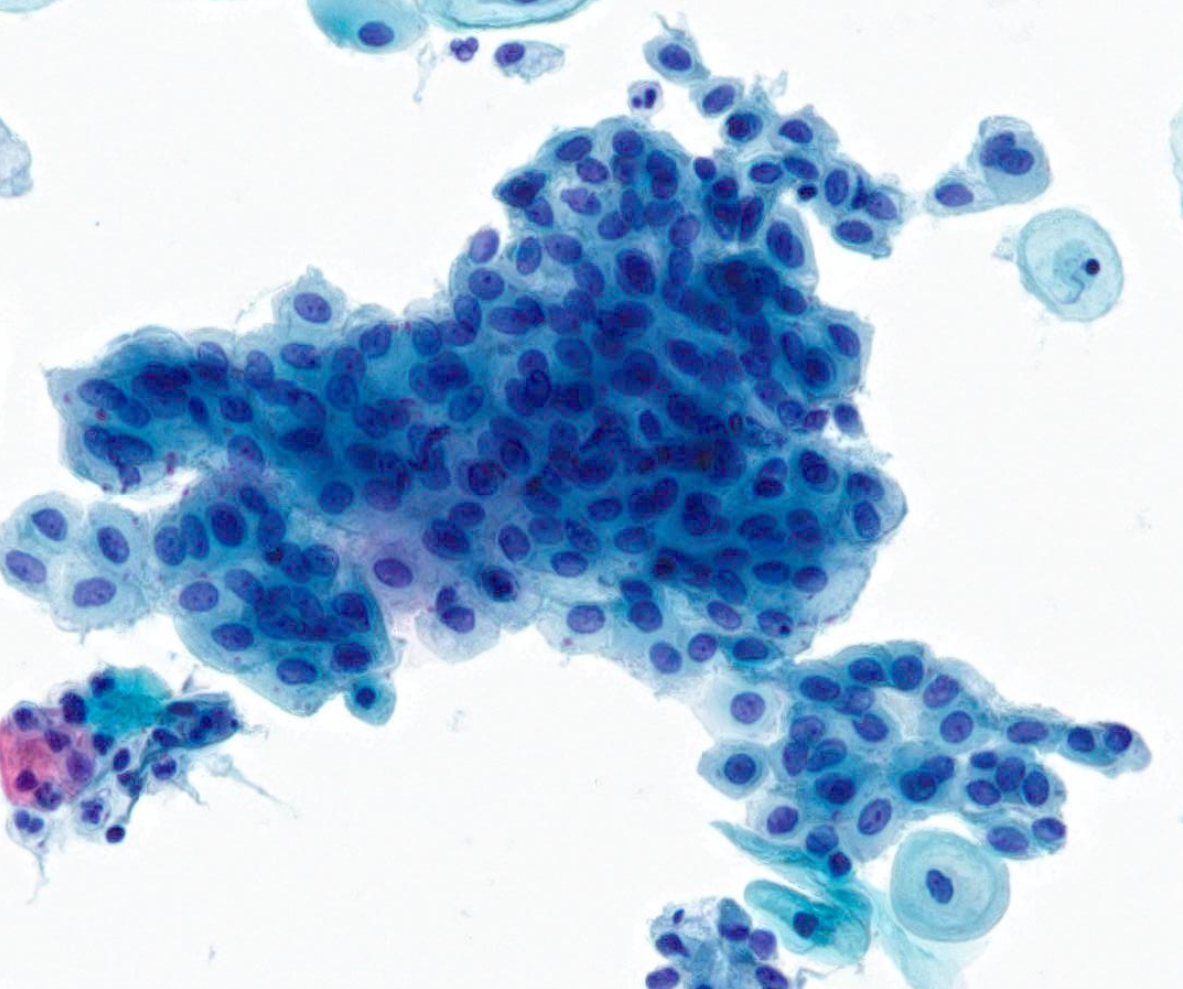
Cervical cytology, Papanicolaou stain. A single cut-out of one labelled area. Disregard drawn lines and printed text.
Interpretation: squamous metaplasia.